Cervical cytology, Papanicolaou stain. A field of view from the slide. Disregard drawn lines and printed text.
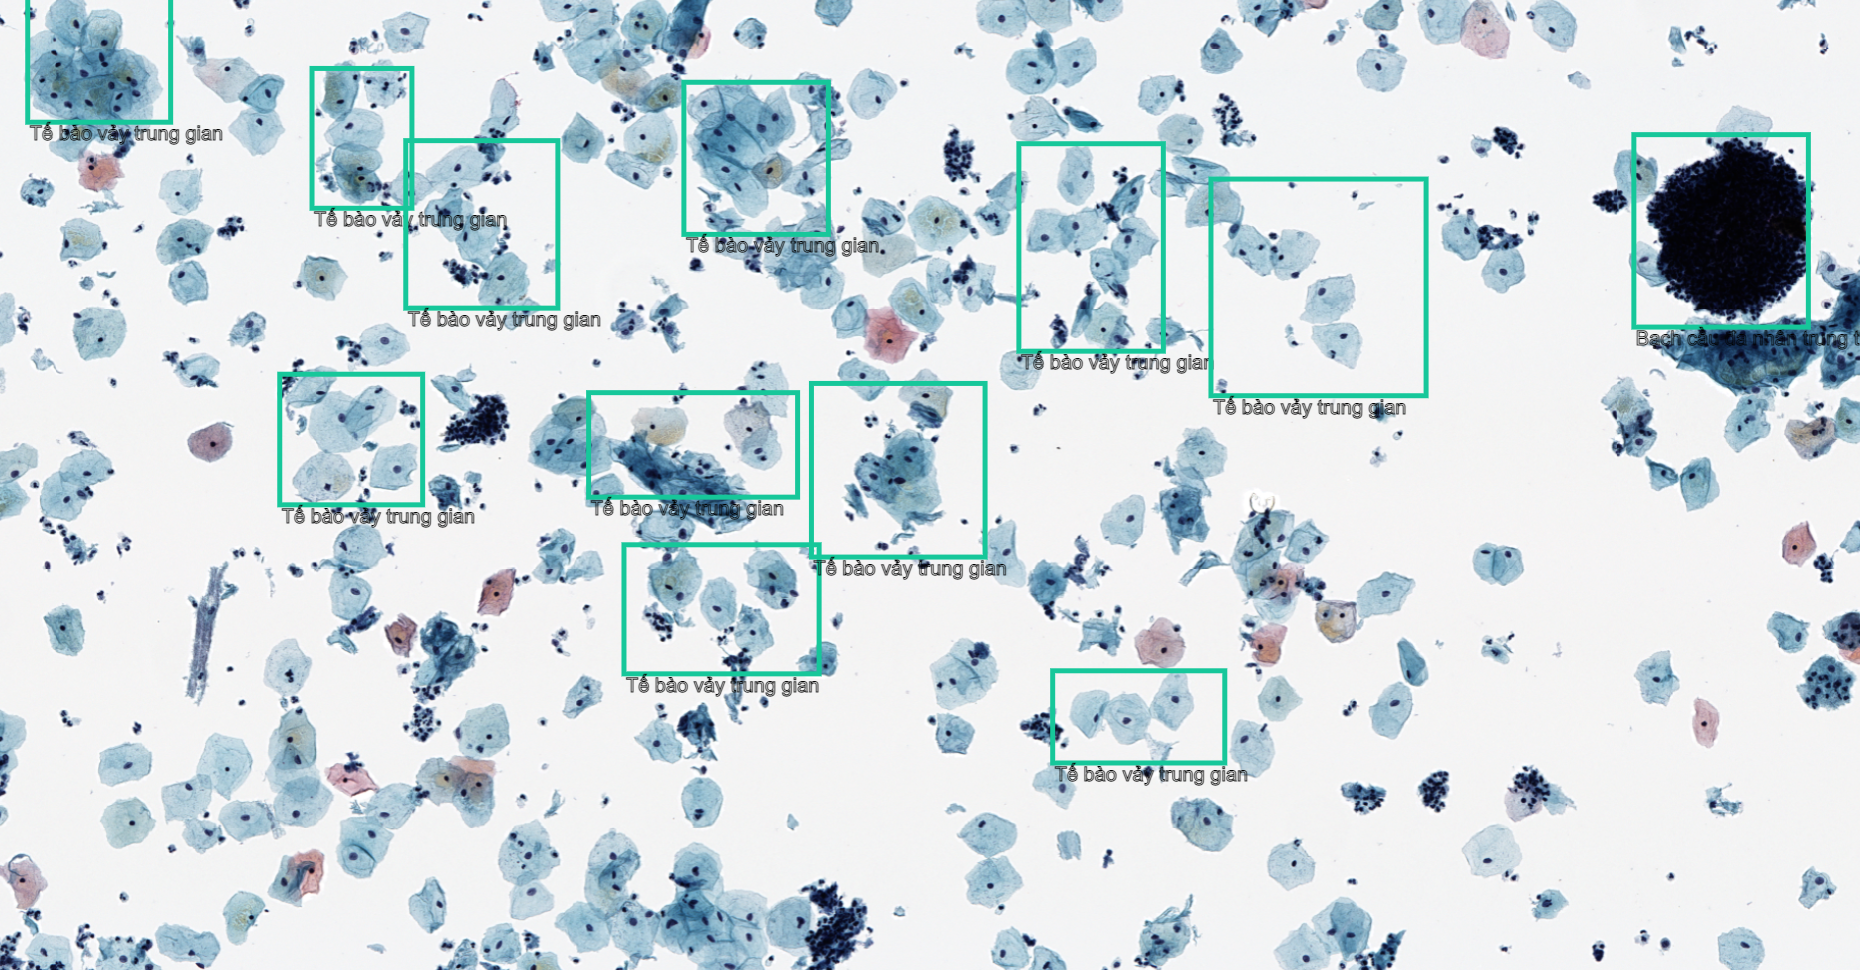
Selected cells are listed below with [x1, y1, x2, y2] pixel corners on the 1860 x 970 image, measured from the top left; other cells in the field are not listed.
Intermediate squamous cell(s) at [28, 0, 171, 122]
Superficial squamous cell(s) at [177, 403, 251, 488]
Intermediate squamous cell(s) at [312, 68, 412, 208]
Intermediate squamous cell(s) at [589, 393, 798, 497]
Intermediate squamous cell(s) at [684, 82, 828, 234]
Intermediate squamous cell(s) at [811, 383, 985, 557]
Superficial squamous cell(s) at [865, 302, 921, 370]
Polymorphonuclear neutrophil(s) at [1634, 135, 1808, 327]
Superficial squamous cell(s) at [1769, 503, 1827, 580]